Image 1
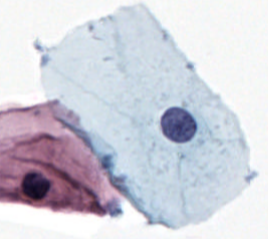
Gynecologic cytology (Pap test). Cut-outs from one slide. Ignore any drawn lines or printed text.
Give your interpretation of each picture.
Seen here: intermediate squamous cell(s) (category: normal cellular component).
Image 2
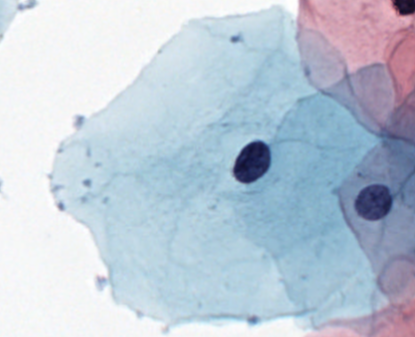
Interpretation: intermediate squamous cell(s).
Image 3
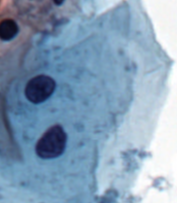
Intermediate squamous cell(s). Category: normal cellular component.
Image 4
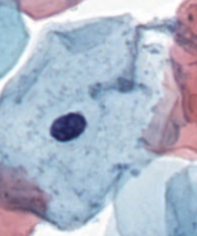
Interpretation: intermediate squamous cell(s).
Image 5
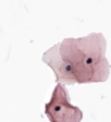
Read as superficial squamous cell(s).
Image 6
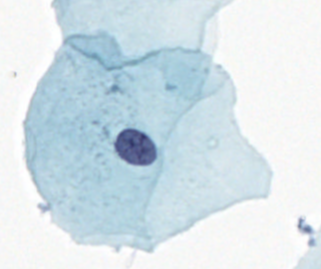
This shows intermediate squamous cell(s).
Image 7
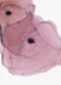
Superficial squamous cell(s). Category: normal cellular component.
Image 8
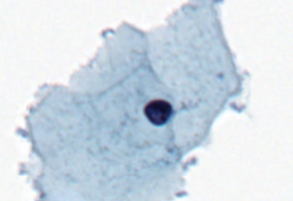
Intermediate squamous cell(s). Category: normal cellular component.